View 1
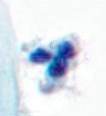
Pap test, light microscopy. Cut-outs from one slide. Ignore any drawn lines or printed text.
{"finding": "neutrophil(s)"}
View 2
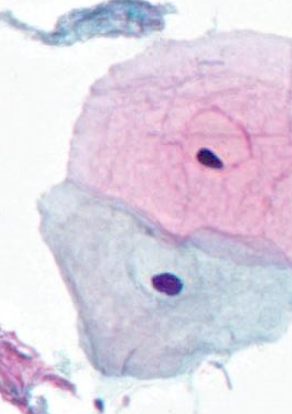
{"finding": "superficial squamous cell(s)", "category": "normal cellular component"}
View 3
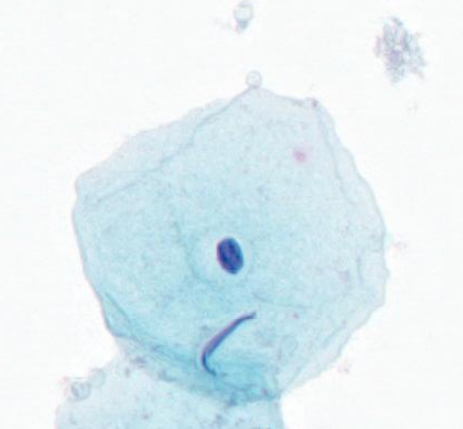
{"finding": "superficial squamous cell(s)", "category": "normal cellular component"}
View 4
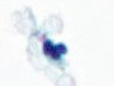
{"finding": "neutrophil(s)"}
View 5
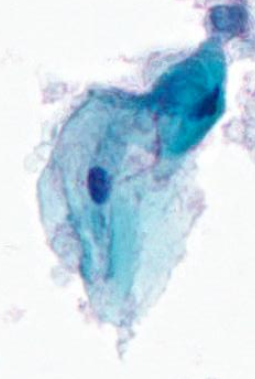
{"finding": "intermediate squamous cell(s)", "category": "normal cellular component"}